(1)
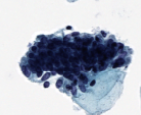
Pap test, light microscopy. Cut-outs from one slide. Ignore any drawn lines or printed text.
Finding: endocervical cell(s)
Category: normal cellular component
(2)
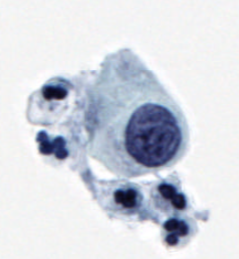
Finding: ASC-H
Category: epithelial cell abnormality, squamous
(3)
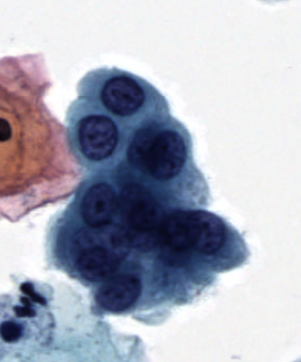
Finding: squamous metaplasia
Category: non-neoplastic finding
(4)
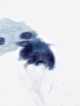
Finding: endocervical cell(s)
Category: normal cellular component
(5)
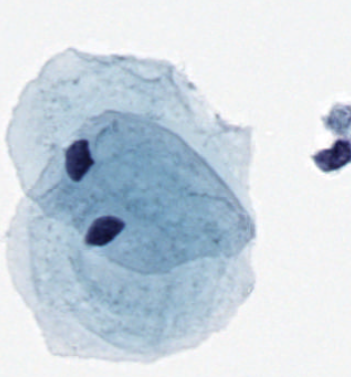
Finding: intermediate squamous cell(s)
Category: normal cellular component
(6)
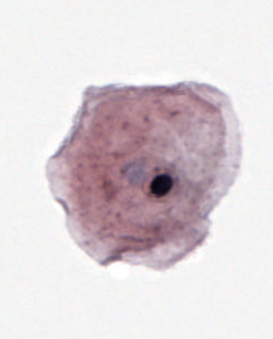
Finding: superficial squamous cell(s)
Category: normal cellular component